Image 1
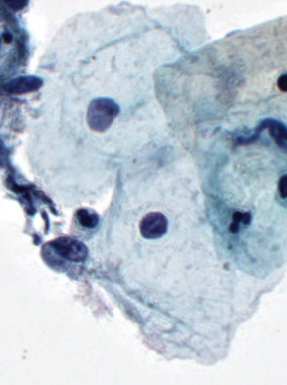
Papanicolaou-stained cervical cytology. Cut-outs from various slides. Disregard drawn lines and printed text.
Finding: intermediate squamous cell(s)
Category: normal cellular component
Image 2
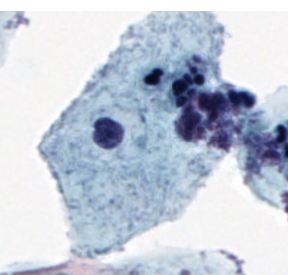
Finding: intermediate squamous cell(s)
Category: normal cellular component
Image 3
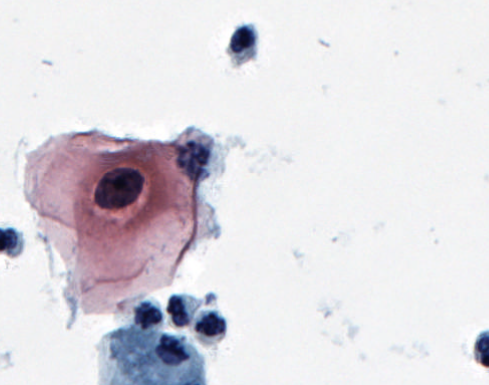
Finding: squamous cell(s) with a perinuclear halo
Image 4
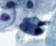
Finding: endocervical cell(s)
Category: normal cellular component
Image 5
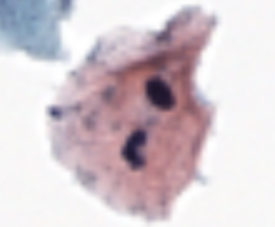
Finding: superficial squamous cell(s)
Category: normal cellular component
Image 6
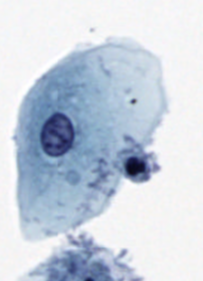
Finding: intermediate squamous cell(s)
Category: normal cellular component
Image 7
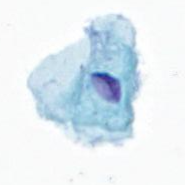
Finding: intermediate squamous cell(s)
Category: normal cellular component
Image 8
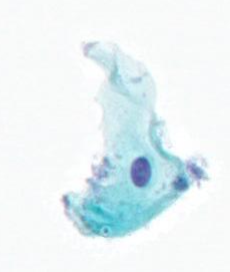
Finding: intermediate squamous cell(s)
Category: normal cellular component